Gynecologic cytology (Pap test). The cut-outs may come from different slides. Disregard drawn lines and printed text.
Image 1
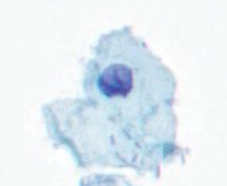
Finding: intermediate squamous cell(s)
Category: normal cellular component
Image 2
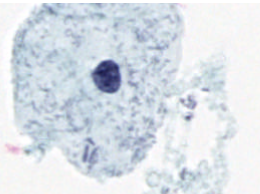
Finding: intermediate squamous cell(s)
Category: normal cellular component
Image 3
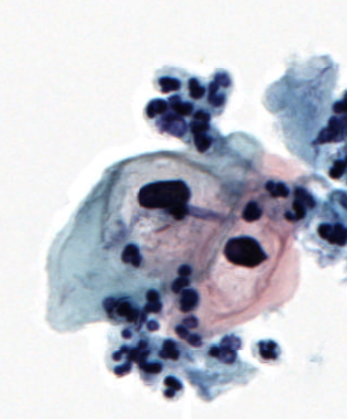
Finding: LSIL
Category: epithelial cell abnormality, squamous